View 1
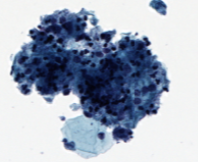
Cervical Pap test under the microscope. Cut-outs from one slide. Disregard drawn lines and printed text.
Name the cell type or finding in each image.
Read as polymorphonuclear neutrophil(s).
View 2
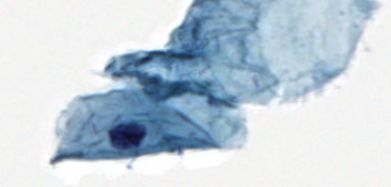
Read as intermediate squamous cell(s).
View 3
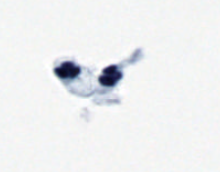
Polymorphonuclear neutrophil(s).
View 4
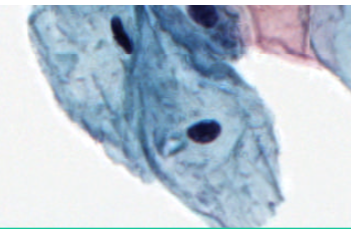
Superficial squamous cell(s).